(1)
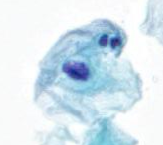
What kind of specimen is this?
Papanicolaou-stained cervical cytology.
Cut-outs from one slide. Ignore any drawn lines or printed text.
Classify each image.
Read as intermediate squamous cell(s).
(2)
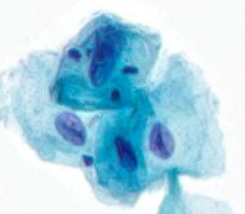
Interpretation: intermediate squamous cell(s).
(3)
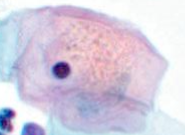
The finding here is superficial squamous cell(s).
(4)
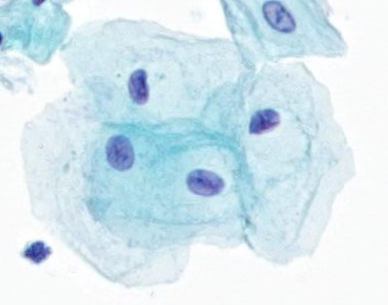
Intermediate squamous cell(s).
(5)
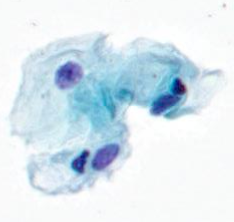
Interpretation: intermediate squamous cell(s).
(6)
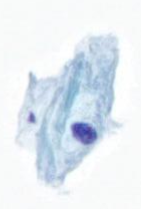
Read as intermediate squamous cell(s).
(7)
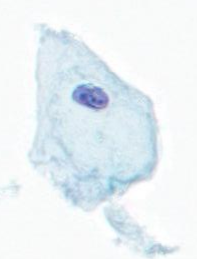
Seen here: intermediate squamous cell(s) (category: normal cellular component).
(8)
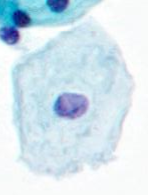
This shows intermediate squamous cell(s).